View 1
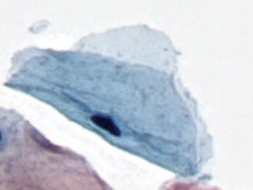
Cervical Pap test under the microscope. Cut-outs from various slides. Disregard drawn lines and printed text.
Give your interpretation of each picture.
This shows intermediate squamous cell(s).
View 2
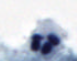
Interpretation: neutrophil(s).
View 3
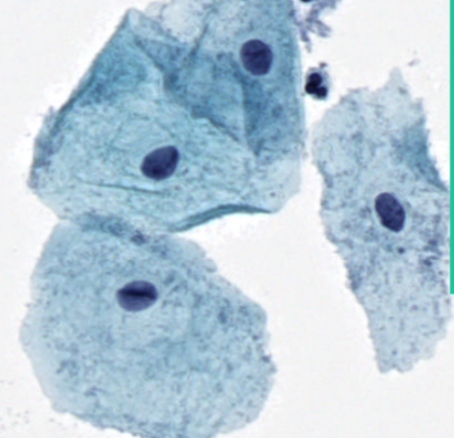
This shows intermediate squamous cell(s).
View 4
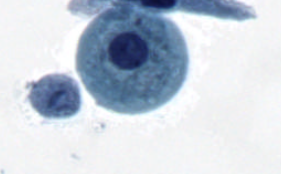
Read as parabasal cell(s).
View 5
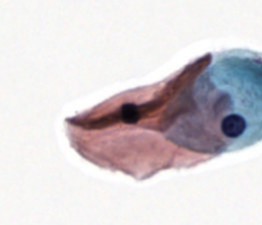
The finding here is superficial squamous cell(s).